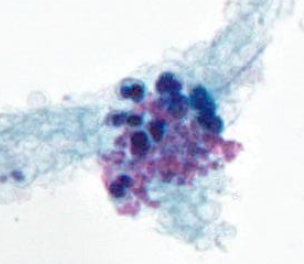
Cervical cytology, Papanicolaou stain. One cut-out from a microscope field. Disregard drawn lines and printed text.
Read as polymorphonuclear neutrophil(s).